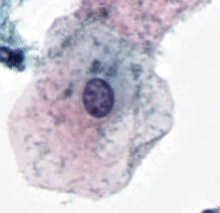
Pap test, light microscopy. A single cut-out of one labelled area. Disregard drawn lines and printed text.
Interpretation: intermediate squamous cell(s).